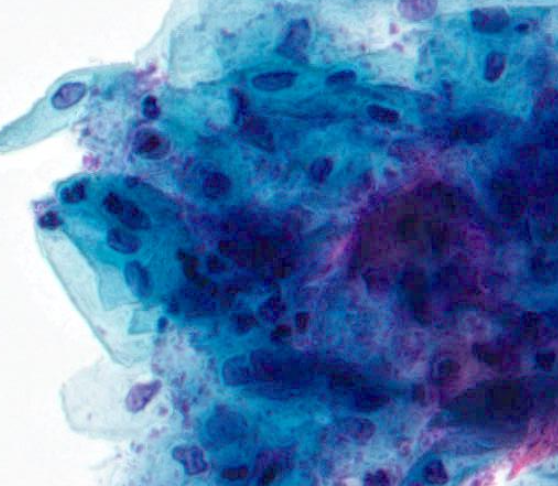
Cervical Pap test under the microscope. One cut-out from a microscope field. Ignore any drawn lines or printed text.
{"finding": "Gardnerella vaginalis", "category": "organism"}